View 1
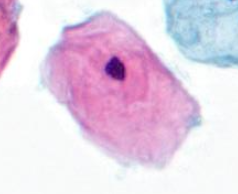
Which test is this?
Papanicolaou-stained cervical cytology.
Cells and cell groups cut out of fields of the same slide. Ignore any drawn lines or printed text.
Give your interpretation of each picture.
Superficial squamous cell(s).
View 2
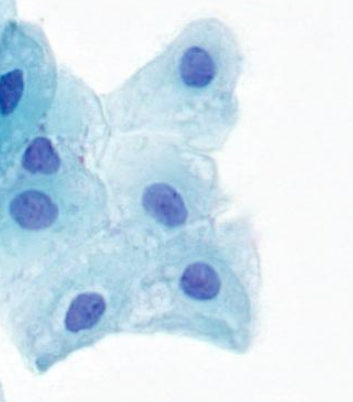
Interpretation: intermediate squamous cell(s).
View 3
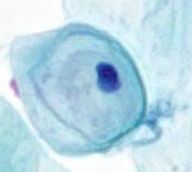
Intermediate squamous cell(s).